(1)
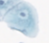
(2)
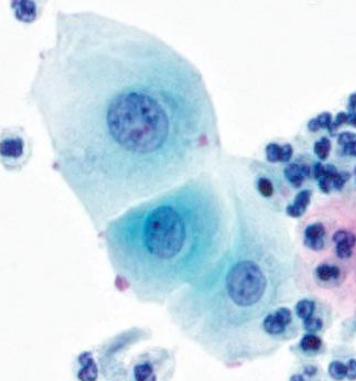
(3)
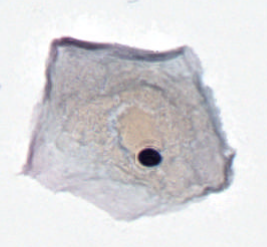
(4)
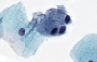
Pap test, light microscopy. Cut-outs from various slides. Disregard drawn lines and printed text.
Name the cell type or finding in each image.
Image 1: squamous cell(s) with a perinuclear halo
Image 2: intermediate squamous cell(s)
Image 3: superficial squamous cell(s)
Image 4: endocervical cell(s)